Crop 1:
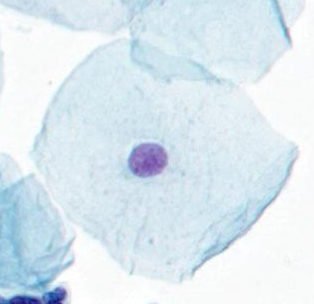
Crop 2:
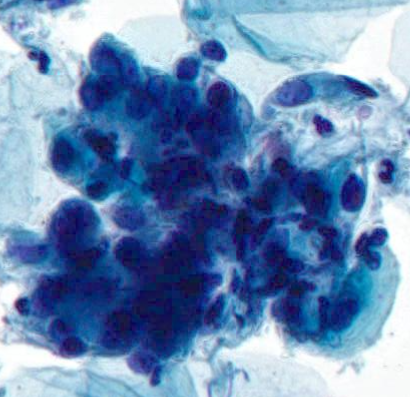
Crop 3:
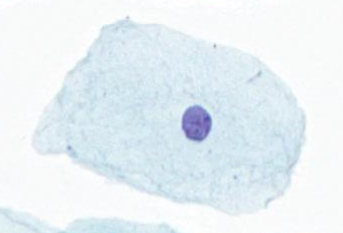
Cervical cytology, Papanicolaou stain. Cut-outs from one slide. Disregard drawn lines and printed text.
{"crop_1": "intermediate squamous cell(s)", "crop_2": "endocervical cell(s)", "crop_3": "intermediate squamous cell(s)"}